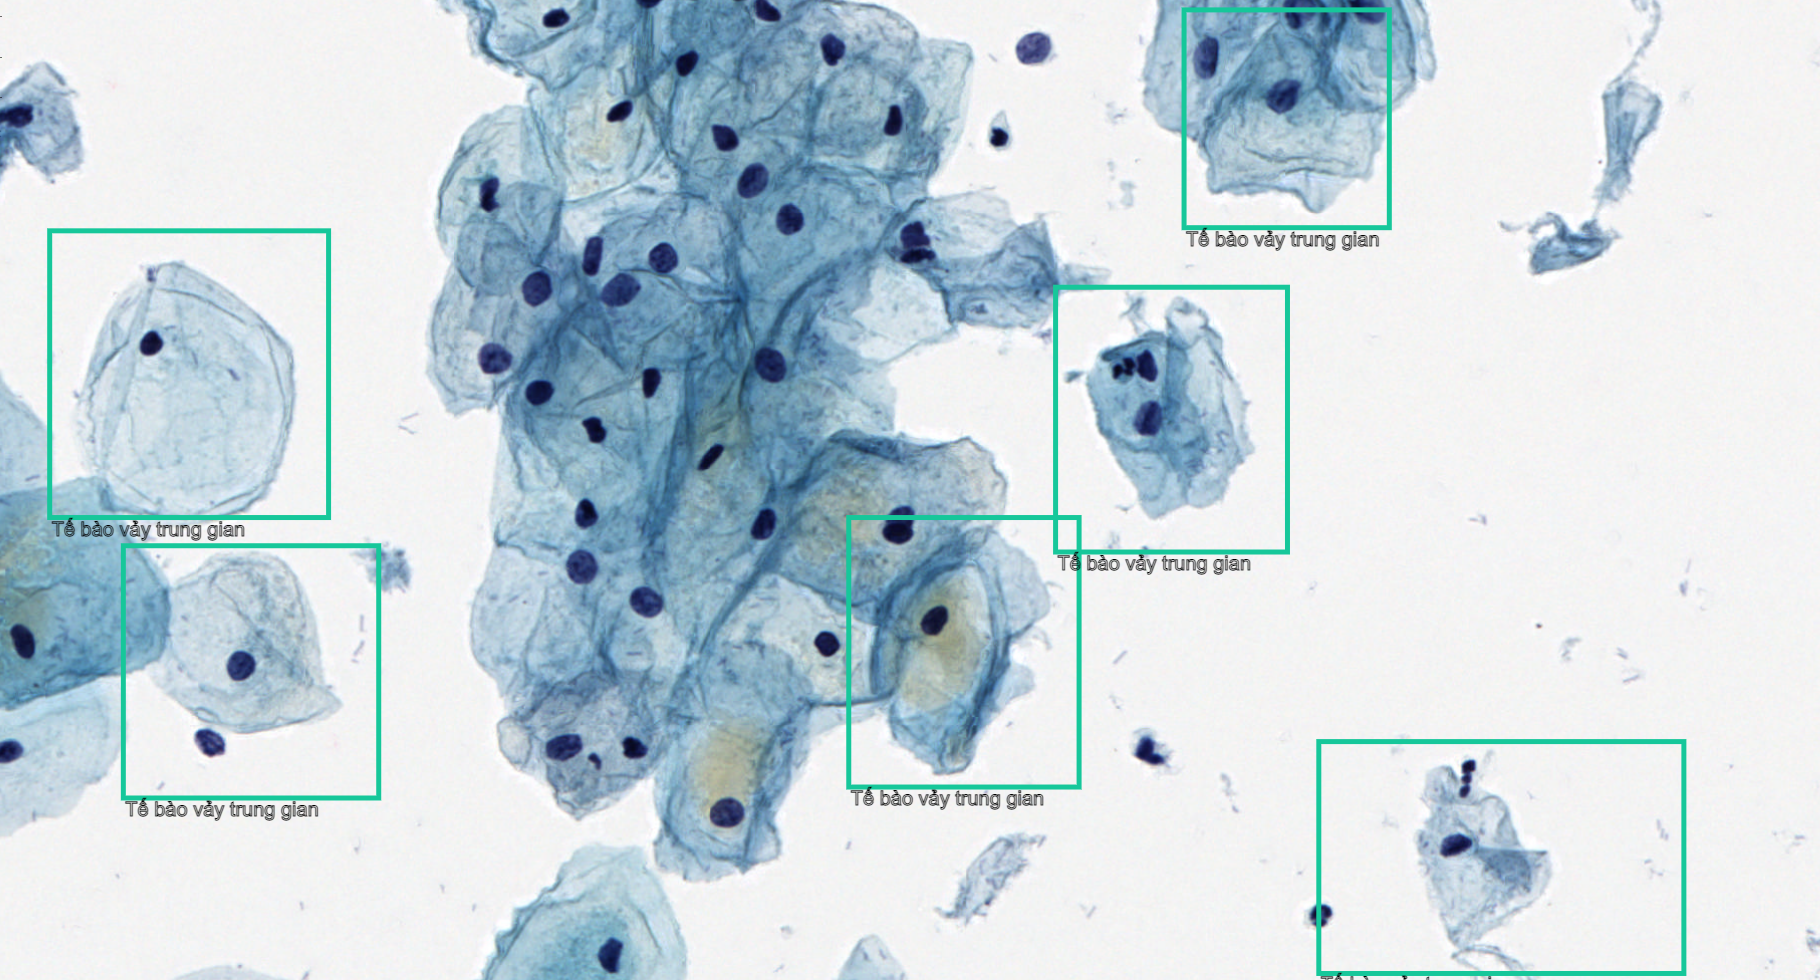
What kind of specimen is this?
Gynecologic cytology (Pap test).
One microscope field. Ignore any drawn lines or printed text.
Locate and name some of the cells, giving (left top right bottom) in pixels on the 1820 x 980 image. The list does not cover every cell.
Intermediate squamous cell(s) at (123 546 379 798)
Intermediate squamous cell(s) at (134 547 361 735)
Intermediate squamous cell(s) at (636 613 827 887)
Intermediate squamous cell(s) at (849 518 1079 787)
Lymphocyte(s) at (993 15 1078 74)
Intermediate squamous cell(s) at (1056 287 1287 552)
Intermediate squamous cell(s) at (1184 10 1389 228)
Intermediate squamous cell(s) at (1319 742 1684 973)
Intermediate squamous cell(s) at (1399 746 1595 978)